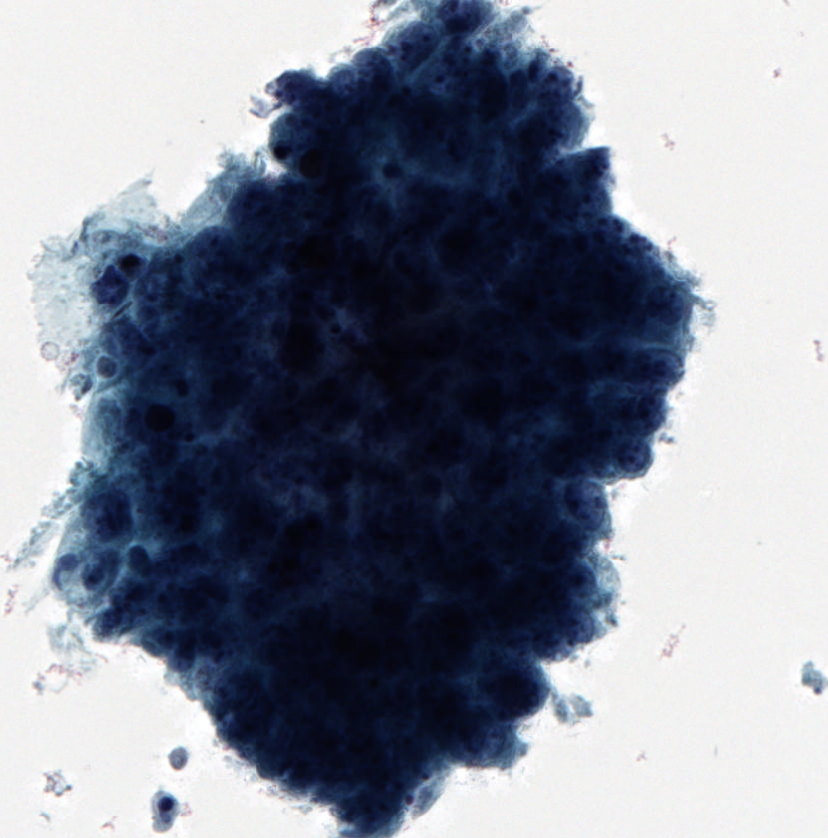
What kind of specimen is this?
Gynecologic cytology (Pap test).
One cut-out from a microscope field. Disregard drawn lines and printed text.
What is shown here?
Interpretation: HSIL.